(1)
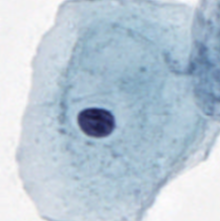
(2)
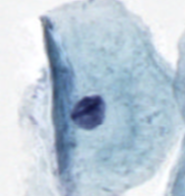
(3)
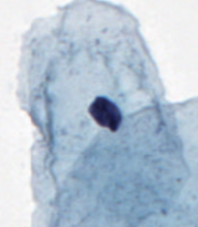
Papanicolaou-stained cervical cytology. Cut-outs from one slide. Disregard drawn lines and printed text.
Image 1: intermediate squamous cell(s)
Image 2: intermediate squamous cell(s)
Image 3: superficial squamous cell(s)